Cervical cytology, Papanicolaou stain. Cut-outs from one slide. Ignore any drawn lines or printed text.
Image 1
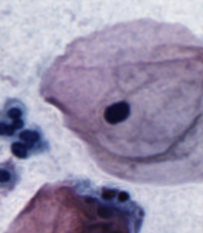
Interpretation: superficial squamous cell(s).
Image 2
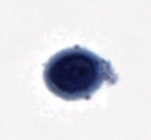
This shows ASC-H.
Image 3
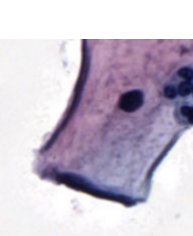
Read as superficial squamous cell(s).
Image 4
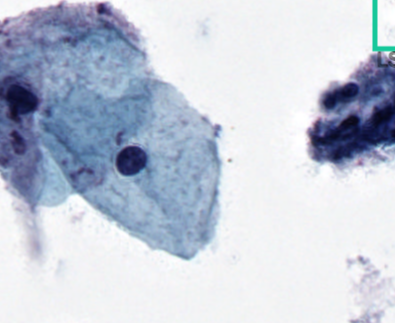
Intermediate squamous cell(s). Category: normal cellular component.
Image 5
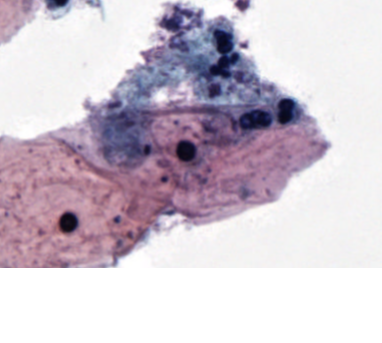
This shows superficial squamous cell(s).